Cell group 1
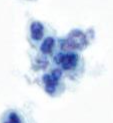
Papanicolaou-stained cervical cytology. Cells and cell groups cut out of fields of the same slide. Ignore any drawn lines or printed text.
Finding: polymorphonuclear neutrophil(s)
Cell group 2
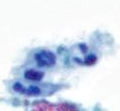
Finding: polymorphonuclear neutrophil(s)
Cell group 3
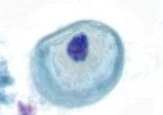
Finding: squamous cell(s) with a perinuclear halo
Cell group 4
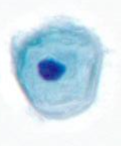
Finding: intermediate squamous cell(s)
Category: normal cellular component
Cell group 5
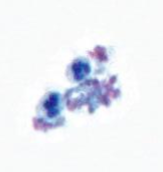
Finding: polymorphonuclear neutrophil(s)
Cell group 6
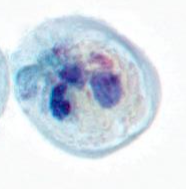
Finding: intermediate squamous cell(s)
Category: normal cellular component
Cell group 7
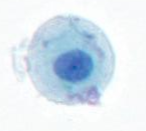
Finding: parabasal cell(s)
Category: normal cellular component
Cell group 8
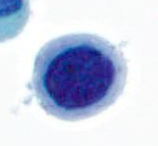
Finding: high-grade squamous intraepithelial lesion (HSIL)
Category: epithelial cell abnormality, squamous